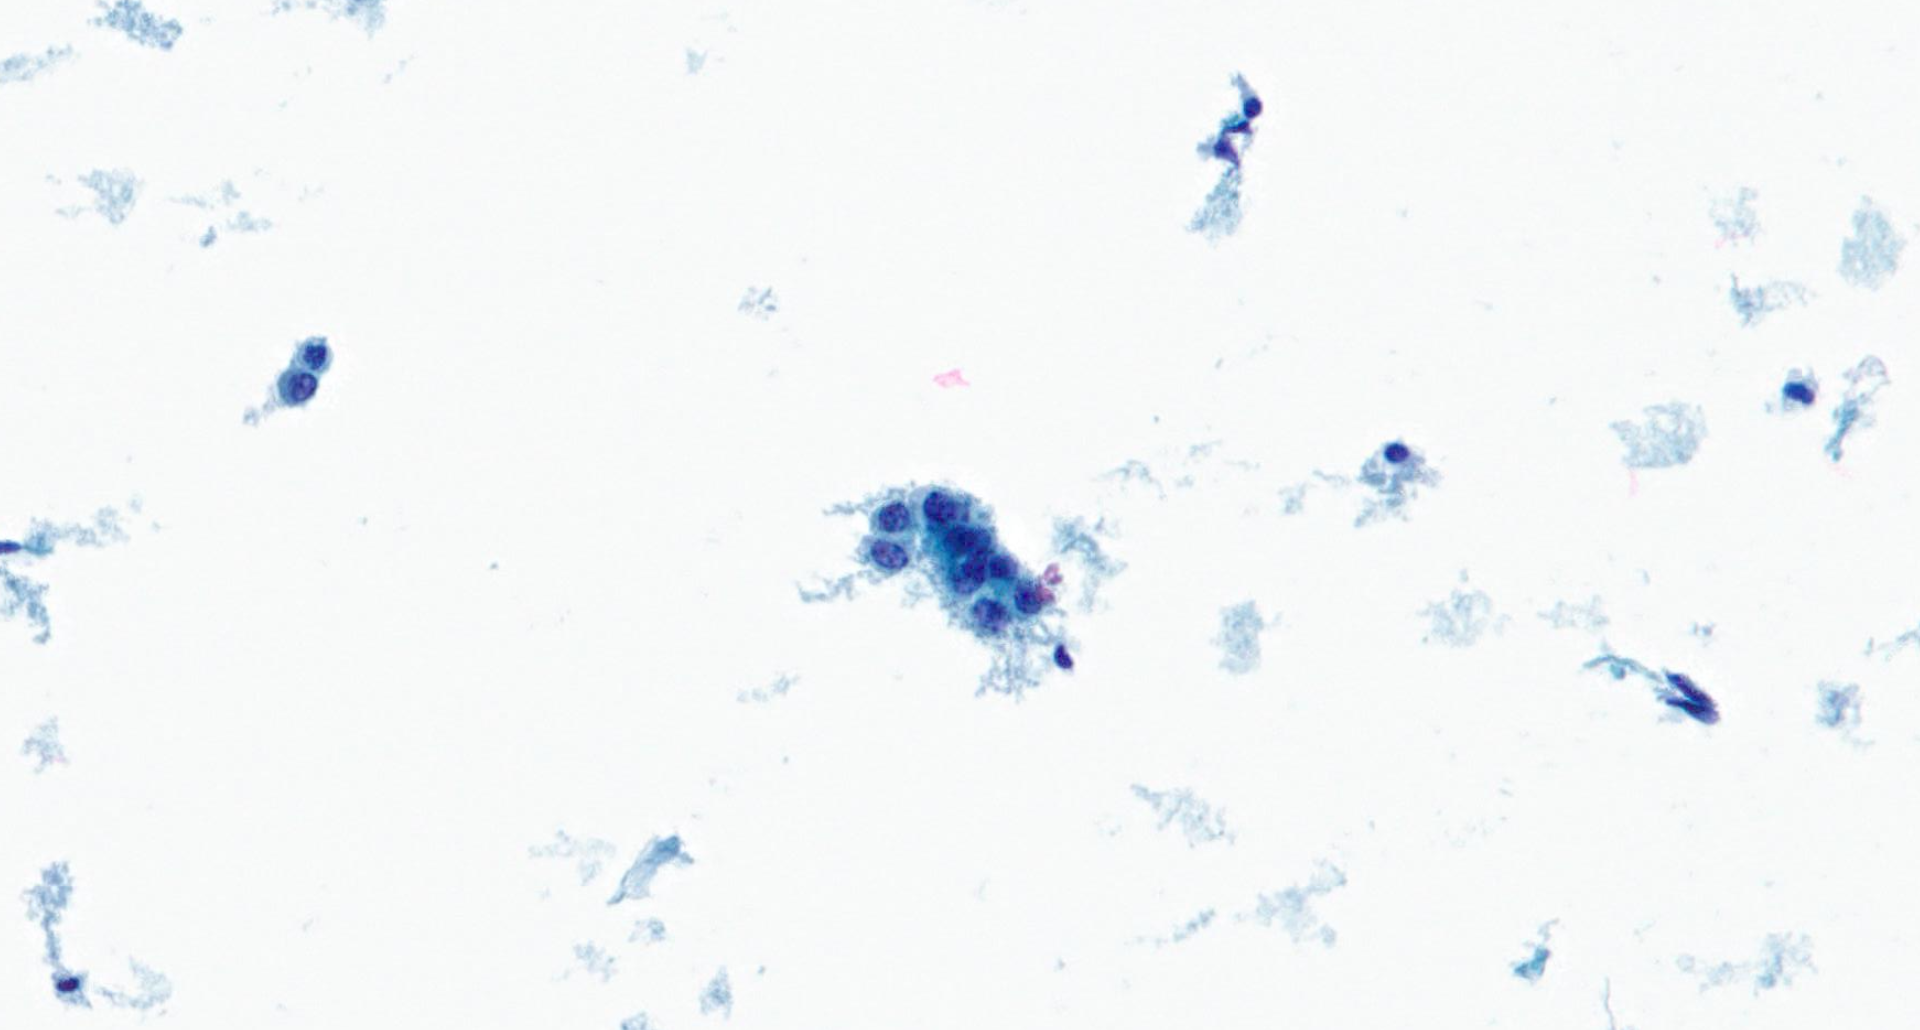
Cervical Pap test under the microscope.
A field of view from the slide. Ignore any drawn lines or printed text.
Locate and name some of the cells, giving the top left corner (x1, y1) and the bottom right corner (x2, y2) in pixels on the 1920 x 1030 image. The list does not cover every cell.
Parabasal cell(s) at x1=787, y1=451, x2=1117, y2=735